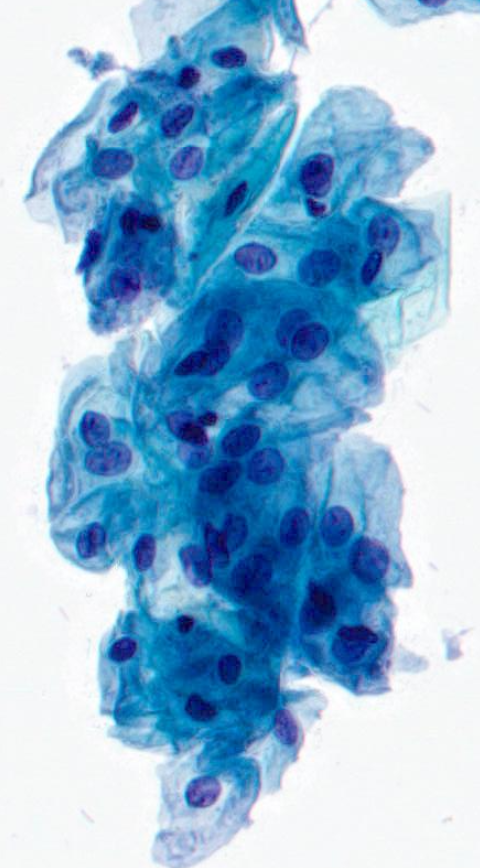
Cervical Pap test under the microscope.
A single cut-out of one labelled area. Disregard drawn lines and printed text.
Read as intermediate squamous cell(s).